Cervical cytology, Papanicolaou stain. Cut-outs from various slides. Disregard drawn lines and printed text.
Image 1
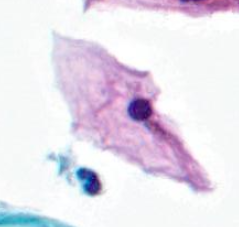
The finding here is superficial squamous cell(s).
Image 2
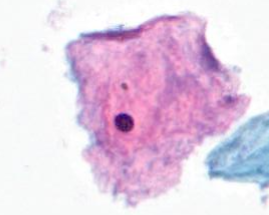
Read as Gardnerella vaginalis.
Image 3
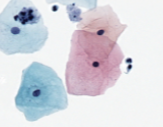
Interpretation: superficial squamous cell(s).